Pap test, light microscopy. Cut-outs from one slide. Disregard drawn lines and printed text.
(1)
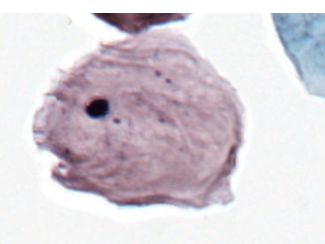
Interpretation: superficial squamous cell(s).
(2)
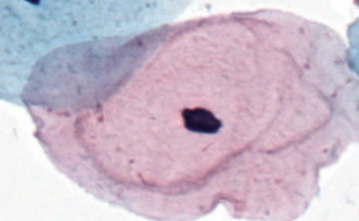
Superficial squamous cell(s).
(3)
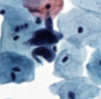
Atypical glandular cells, favor neoplastic (AGC-FN).
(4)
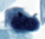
The finding here is atypical glandular cells, favor neoplastic (AGC-FN).
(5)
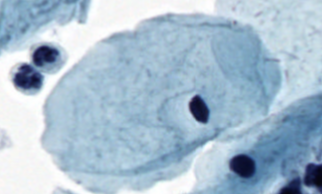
Read as superficial squamous cell(s).
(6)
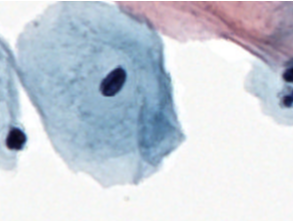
The finding here is intermediate squamous cell(s).